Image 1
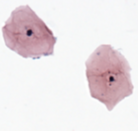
Cervical Pap test under the microscope.
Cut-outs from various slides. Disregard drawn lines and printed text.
Interpretation: superficial squamous cell(s).
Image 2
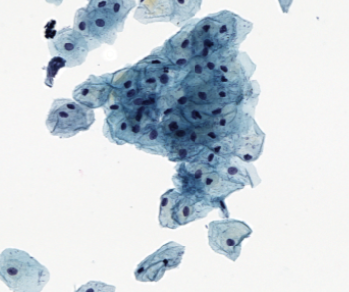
Seen here: intermediate squamous cell(s) (category: normal cellular component).
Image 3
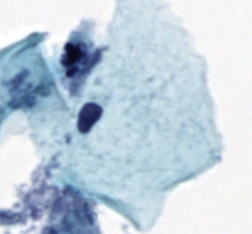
Read as superficial squamous cell(s).
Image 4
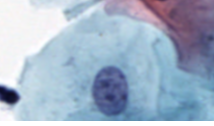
The finding here is intermediate squamous cell(s).
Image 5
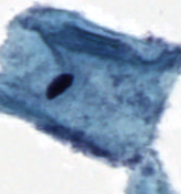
Interpretation: superficial squamous cell(s).
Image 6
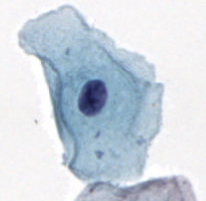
The finding here is intermediate squamous cell(s).